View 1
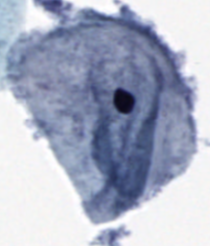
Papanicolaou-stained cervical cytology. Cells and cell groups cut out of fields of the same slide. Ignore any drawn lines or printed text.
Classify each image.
This shows Gardnerella vaginalis.
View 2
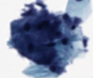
Seen here: Gardnerella vaginalis (category: organism).
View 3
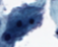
Gardnerella vaginalis. Category: organism.
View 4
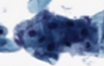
Seen here: Gardnerella vaginalis (category: organism).
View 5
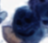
Gardnerella vaginalis. Category: organism.